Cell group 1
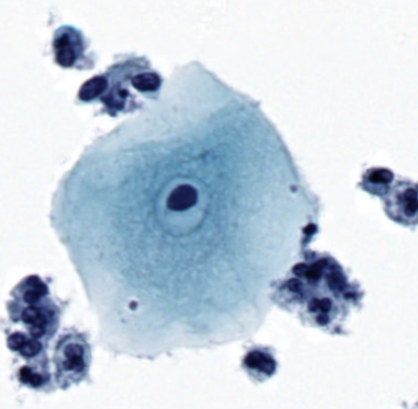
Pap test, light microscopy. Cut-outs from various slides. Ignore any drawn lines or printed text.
{"finding": "superficial squamous cell(s)", "category": "normal cellular component"}
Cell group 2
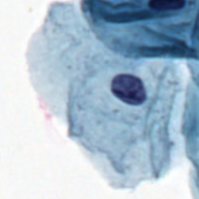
{"finding": "intermediate squamous cell(s)", "category": "normal cellular component"}
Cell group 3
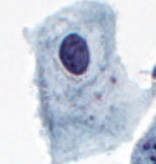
{"finding": "intermediate squamous cell(s)", "category": "normal cellular component"}